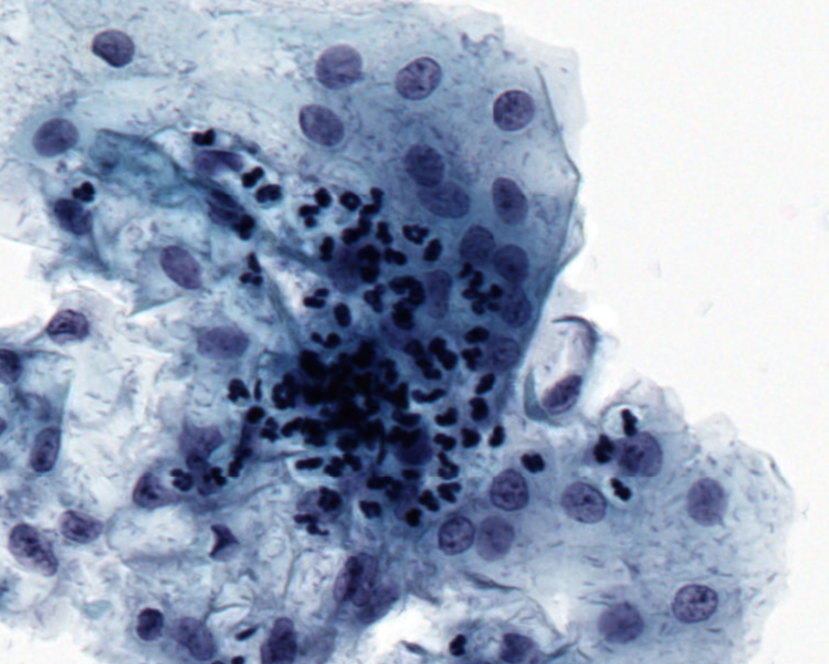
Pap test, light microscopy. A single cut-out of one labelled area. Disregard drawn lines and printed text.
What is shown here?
Read as parabasal cell(s).